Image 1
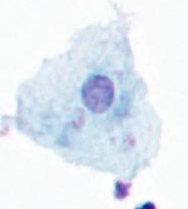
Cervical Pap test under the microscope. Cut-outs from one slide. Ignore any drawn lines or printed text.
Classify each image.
Interpretation: intermediate squamous cell(s).
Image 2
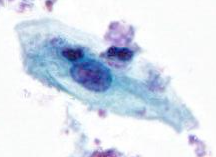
LSIL. Category: epithelial cell abnormality, squamous.
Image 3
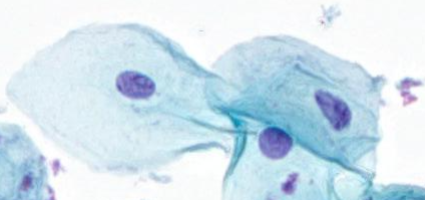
Intermediate squamous cell(s).
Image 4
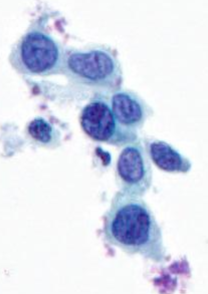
Seen here: HSIL (category: epithelial cell abnormality, squamous).
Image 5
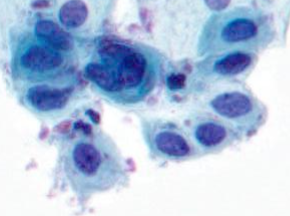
Seen here: parabasal cell(s) (category: normal cellular component).